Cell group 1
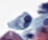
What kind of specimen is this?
Papanicolaou-stained cervical cytology.
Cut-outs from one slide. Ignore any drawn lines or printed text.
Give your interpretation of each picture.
Interpretation: atypical squamous cells of undetermined significance (ASC-US).
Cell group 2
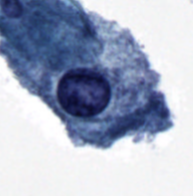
Squamous cell(s) with repair. Category: non-neoplastic finding.
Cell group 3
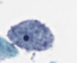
Seen here: Gardnerella vaginalis (category: organism).
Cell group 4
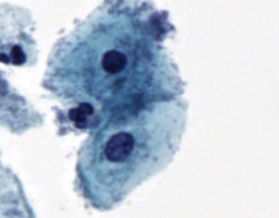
Intermediate squamous cell(s).
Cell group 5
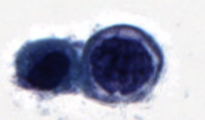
Read as ASC-H.